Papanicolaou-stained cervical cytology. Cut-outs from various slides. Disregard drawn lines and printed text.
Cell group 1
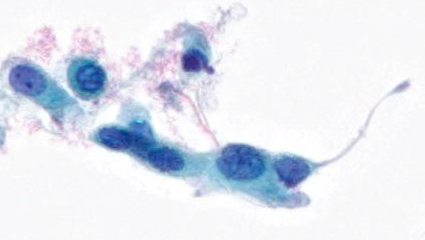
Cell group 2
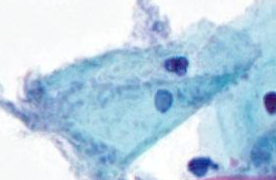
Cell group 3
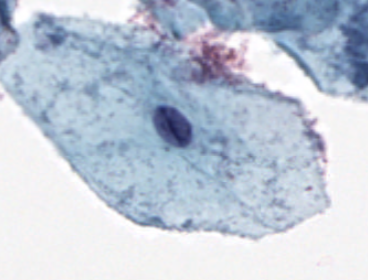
Cell group 1: high-grade squamous intraepithelial lesion (HSIL)
Cell group 2: intermediate squamous cell(s)
Cell group 3: intermediate squamous cell(s)